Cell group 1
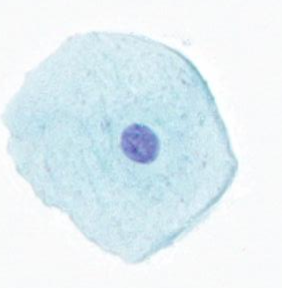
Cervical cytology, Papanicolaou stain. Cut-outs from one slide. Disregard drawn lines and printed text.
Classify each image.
The finding here is intermediate squamous cell(s).
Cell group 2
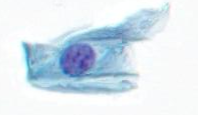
This shows intermediate squamous cell(s).
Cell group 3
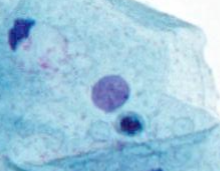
Intermediate squamous cell(s).
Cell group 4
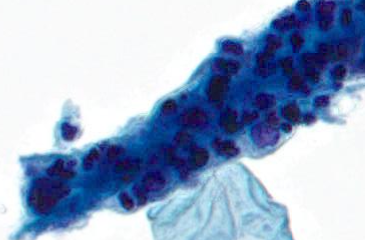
This shows neutrophil(s).